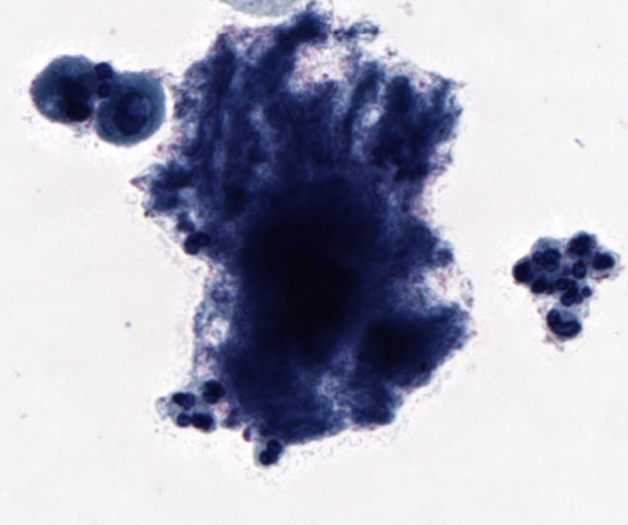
Gynecologic cytology (Pap test).
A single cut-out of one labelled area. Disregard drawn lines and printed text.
Finding: bacteria morphologically consistent with Actinomyces spp.
Category: organism